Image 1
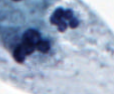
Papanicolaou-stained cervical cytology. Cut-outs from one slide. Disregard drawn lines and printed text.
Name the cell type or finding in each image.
Interpretation: polymorphonuclear neutrophil(s).
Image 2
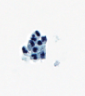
The finding here is polymorphonuclear neutrophil(s).
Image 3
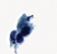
Seen here: squamous metaplasia (category: non-neoplastic finding).
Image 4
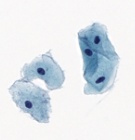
Seen here: intermediate squamous cell(s) (category: normal cellular component).
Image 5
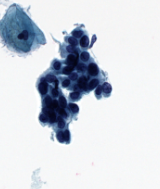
High-grade squamous intraepithelial lesion (HSIL).